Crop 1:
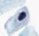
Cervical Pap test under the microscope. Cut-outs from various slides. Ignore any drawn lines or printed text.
Finding: ASC-US
Category: epithelial cell abnormality, squamous
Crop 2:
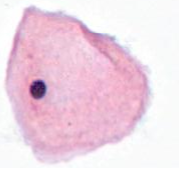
Finding: superficial squamous cell(s)
Category: normal cellular component
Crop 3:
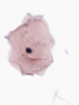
Finding: superficial squamous cell(s)
Category: normal cellular component